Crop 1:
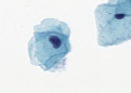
Papanicolaou-stained cervical cytology.
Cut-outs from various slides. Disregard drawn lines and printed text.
Intermediate squamous cell(s). Category: normal cellular component.
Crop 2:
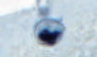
Polymorphonuclear neutrophil(s).
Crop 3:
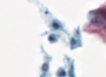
This shows Trichomonas vaginalis.
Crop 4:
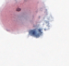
Trichomonas vaginalis. Category: organism.
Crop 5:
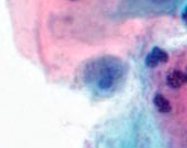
Read as Trichomonas vaginalis.
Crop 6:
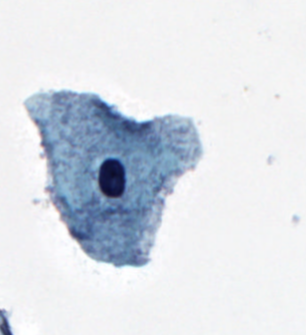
Read as intermediate squamous cell(s).
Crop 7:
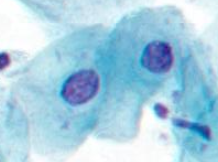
Intermediate squamous cell(s). Category: normal cellular component.
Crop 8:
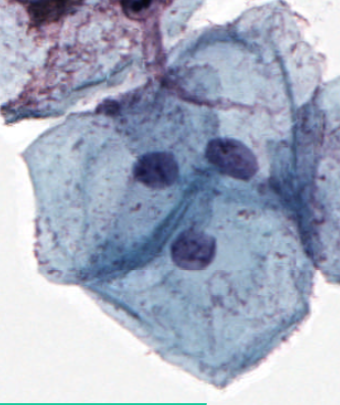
Intermediate squamous cell(s). Category: normal cellular component.